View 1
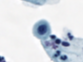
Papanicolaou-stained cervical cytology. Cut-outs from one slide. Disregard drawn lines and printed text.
Finding: squamous metaplasia
Category: non-neoplastic finding
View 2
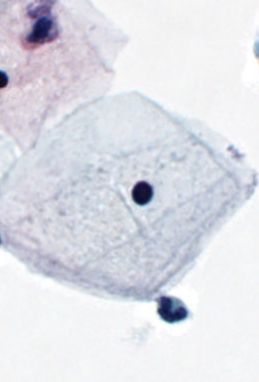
Finding: superficial squamous cell(s)
Category: normal cellular component
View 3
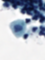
Finding: parabasal cell(s)
Category: normal cellular component
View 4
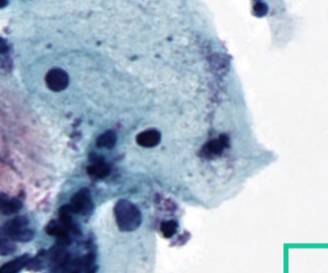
Finding: superficial squamous cell(s)
Category: normal cellular component
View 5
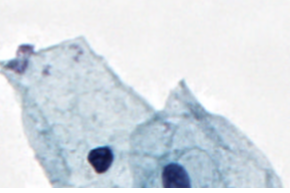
Finding: intermediate squamous cell(s)
Category: normal cellular component